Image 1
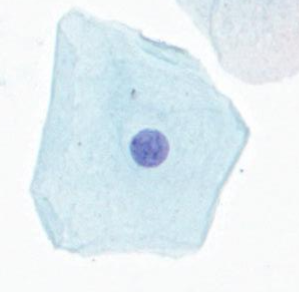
Gynecologic cytology (Pap test).
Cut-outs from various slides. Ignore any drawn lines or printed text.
{"finding": "intermediate squamous cell(s)", "category": "normal cellular component"}
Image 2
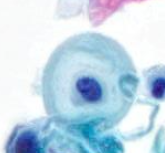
{"finding": "intermediate squamous cell(s)", "category": "normal cellular component"}
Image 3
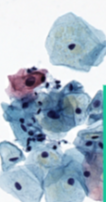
{"finding": "ASC-US", "category": "epithelial cell abnormality, squamous"}
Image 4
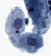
{"finding": "parabasal cell(s)", "category": "normal cellular component"}